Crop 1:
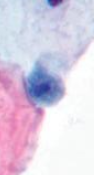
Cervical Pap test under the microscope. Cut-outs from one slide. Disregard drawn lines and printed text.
{"finding": "Trichomonas vaginalis", "category": "organism"}
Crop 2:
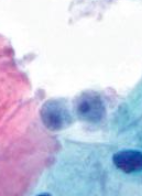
{"finding": "Trichomonas vaginalis", "category": "organism"}
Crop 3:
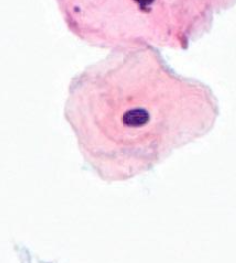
{"finding": "superficial squamous cell(s)", "category": "normal cellular component"}
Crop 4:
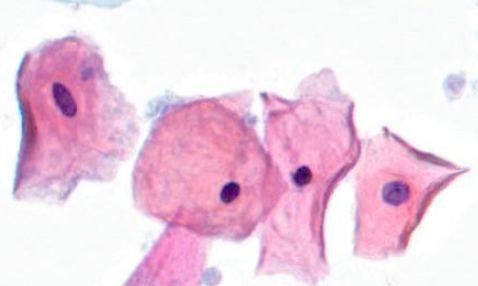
{"finding": "superficial squamous cell(s)", "category": "normal cellular component"}
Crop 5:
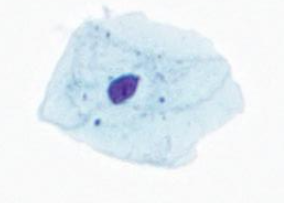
{"finding": "intermediate squamous cell(s)", "category": "normal cellular component"}